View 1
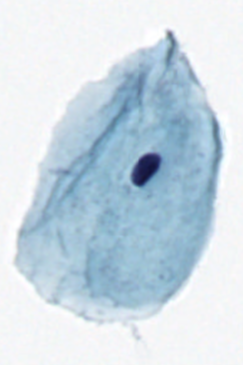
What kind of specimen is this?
Papanicolaou-stained cervical cytology.
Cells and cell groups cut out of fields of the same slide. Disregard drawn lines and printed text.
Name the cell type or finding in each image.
Interpretation: superficial squamous cell(s).
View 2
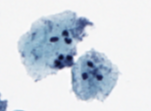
Gardnerella vaginalis.
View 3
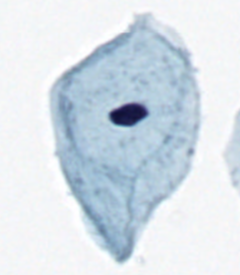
Interpretation: superficial squamous cell(s).
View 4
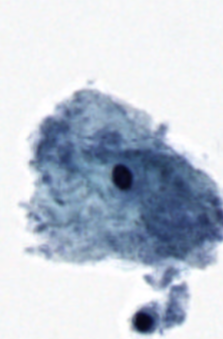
Superficial squamous cell(s). Category: normal cellular component.